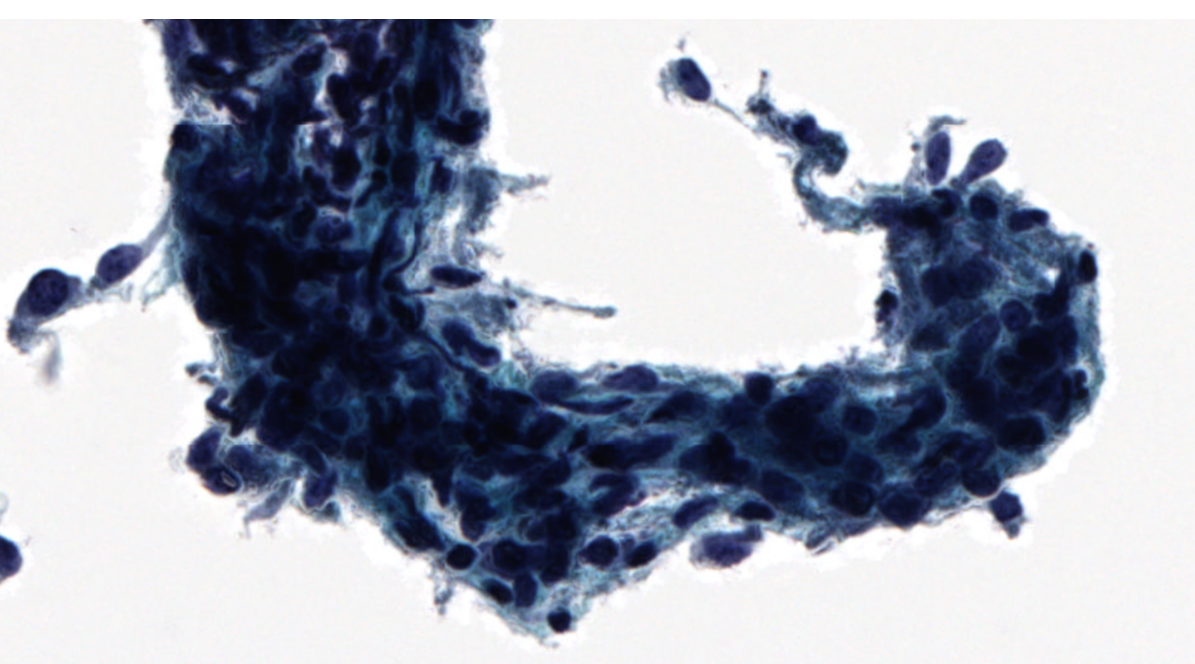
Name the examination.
Cervical cytology, Papanicolaou stain.
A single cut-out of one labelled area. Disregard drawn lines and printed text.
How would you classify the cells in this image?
Seen here: endocervical glandular cell(s) (category: normal cellular component).